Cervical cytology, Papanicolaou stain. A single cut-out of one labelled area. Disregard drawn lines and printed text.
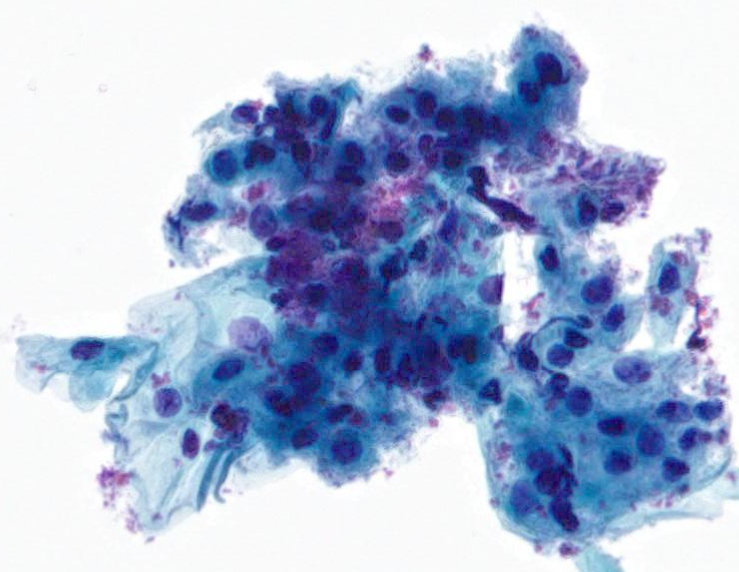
{"finding": "parabasal cell(s)", "category": "normal cellular component"}